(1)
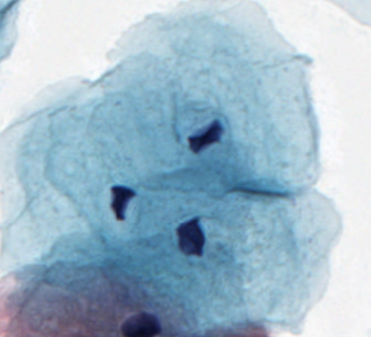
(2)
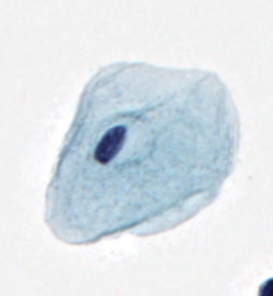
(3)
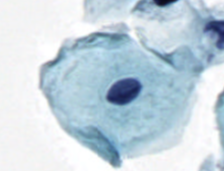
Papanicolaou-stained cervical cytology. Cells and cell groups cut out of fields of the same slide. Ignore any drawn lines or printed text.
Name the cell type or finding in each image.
Image 1: superficial squamous cell(s)
Image 2: superficial squamous cell(s)
Image 3: superficial squamous cell(s)